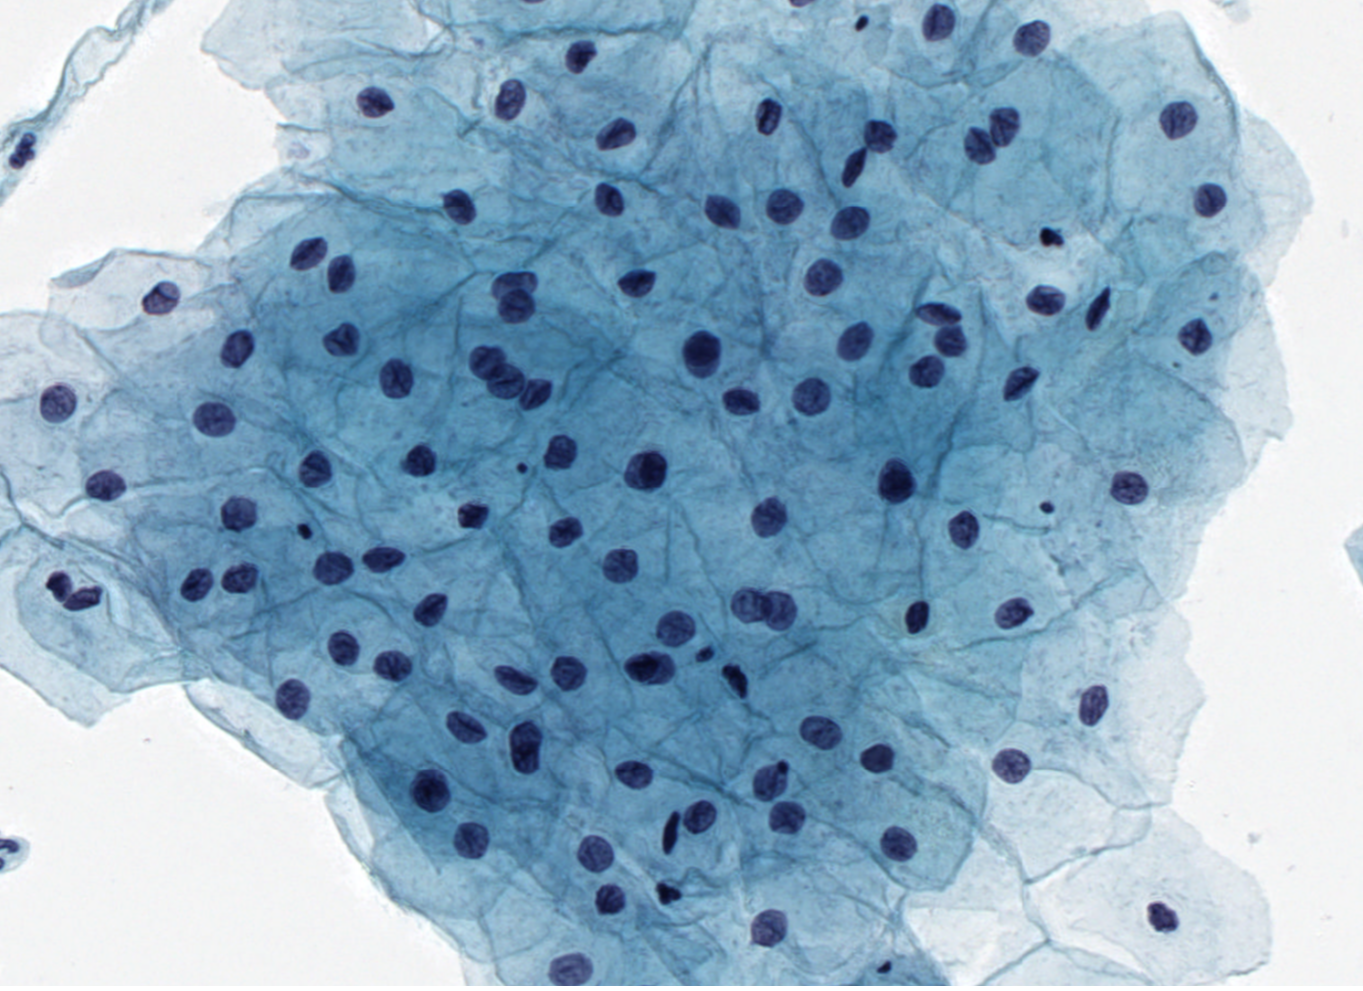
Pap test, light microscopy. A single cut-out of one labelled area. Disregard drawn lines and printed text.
The finding here is intermediate squamous cell(s).